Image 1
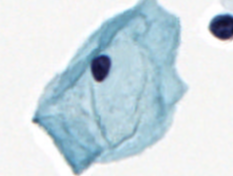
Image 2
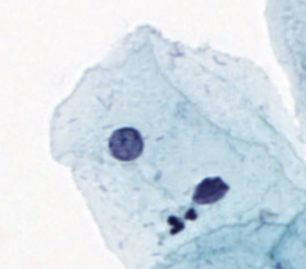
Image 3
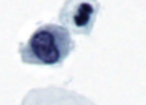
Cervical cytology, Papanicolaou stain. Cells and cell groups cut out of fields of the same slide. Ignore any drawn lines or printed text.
Image 1: superficial squamous cell(s)
Image 2: intermediate squamous cell(s)
Image 3: atypical squamous cells, cannot exclude HSIL (ASC-H)